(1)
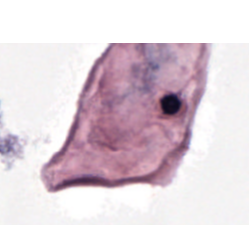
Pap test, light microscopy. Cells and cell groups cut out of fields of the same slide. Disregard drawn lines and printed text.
Superficial squamous cell(s). Category: normal cellular component.
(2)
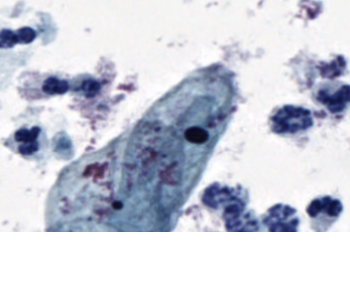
Seen here: shift in flora suggestive of bacterial vaginosis (category: organism).
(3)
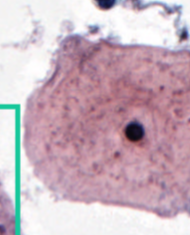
Interpretation: superficial squamous cell(s).
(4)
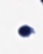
The finding here is atypical squamous cells, cannot exclude HSIL (ASC-H).
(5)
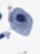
Interpretation: squamous metaplasia.